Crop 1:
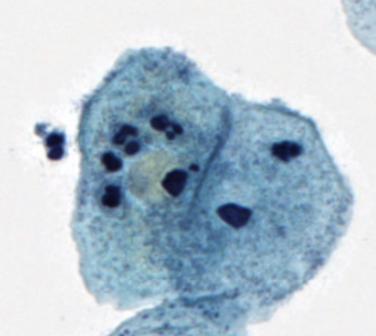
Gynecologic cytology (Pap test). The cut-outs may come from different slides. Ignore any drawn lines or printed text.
Finding: superficial squamous cell(s)
Category: normal cellular component
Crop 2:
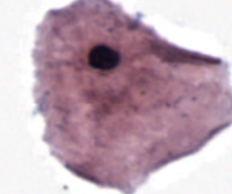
Finding: superficial squamous cell(s)
Category: normal cellular component
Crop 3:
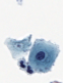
Finding: intermediate squamous cell(s)
Category: normal cellular component
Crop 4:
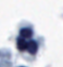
Finding: polymorphonuclear neutrophil(s)
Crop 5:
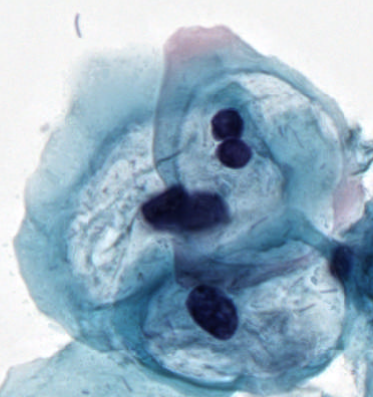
Finding: low-grade squamous intraepithelial lesion (LSIL)
Category: epithelial cell abnormality, squamous
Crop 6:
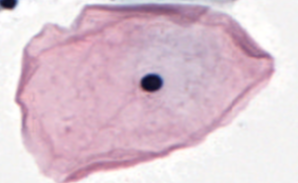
Finding: superficial squamous cell(s)
Category: normal cellular component